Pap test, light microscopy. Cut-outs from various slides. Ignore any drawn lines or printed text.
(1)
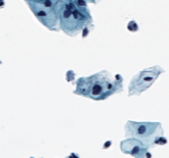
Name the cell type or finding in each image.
Read as intermediate squamous cell(s).
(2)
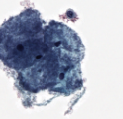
Interpretation: Gardnerella vaginalis (shift in flora suggestive of bacterial vaginosis).
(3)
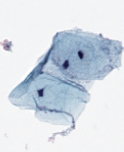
Intermediate squamous cell(s). Category: normal cellular component.
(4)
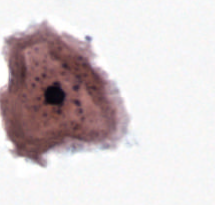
This shows superficial squamous cell(s).
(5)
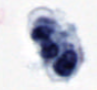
The finding here is neutrophil(s).